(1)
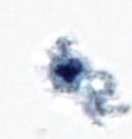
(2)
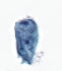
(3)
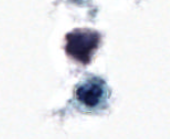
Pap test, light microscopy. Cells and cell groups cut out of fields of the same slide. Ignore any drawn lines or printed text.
Image 1: neutrophil(s)
Image 2: Gardnerella vaginalis
Image 3: neutrophil(s)